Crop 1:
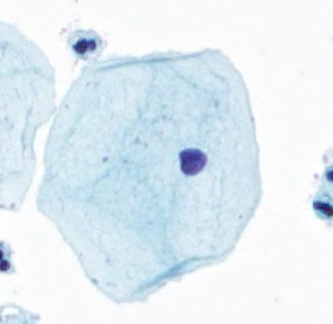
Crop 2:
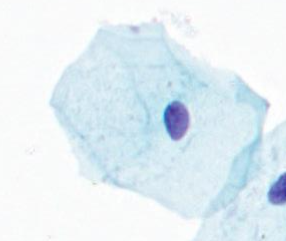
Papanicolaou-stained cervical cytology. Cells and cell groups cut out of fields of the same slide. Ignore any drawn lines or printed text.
{"crop_1": "intermediate squamous cell(s)", "crop_2": "intermediate squamous cell(s)"}